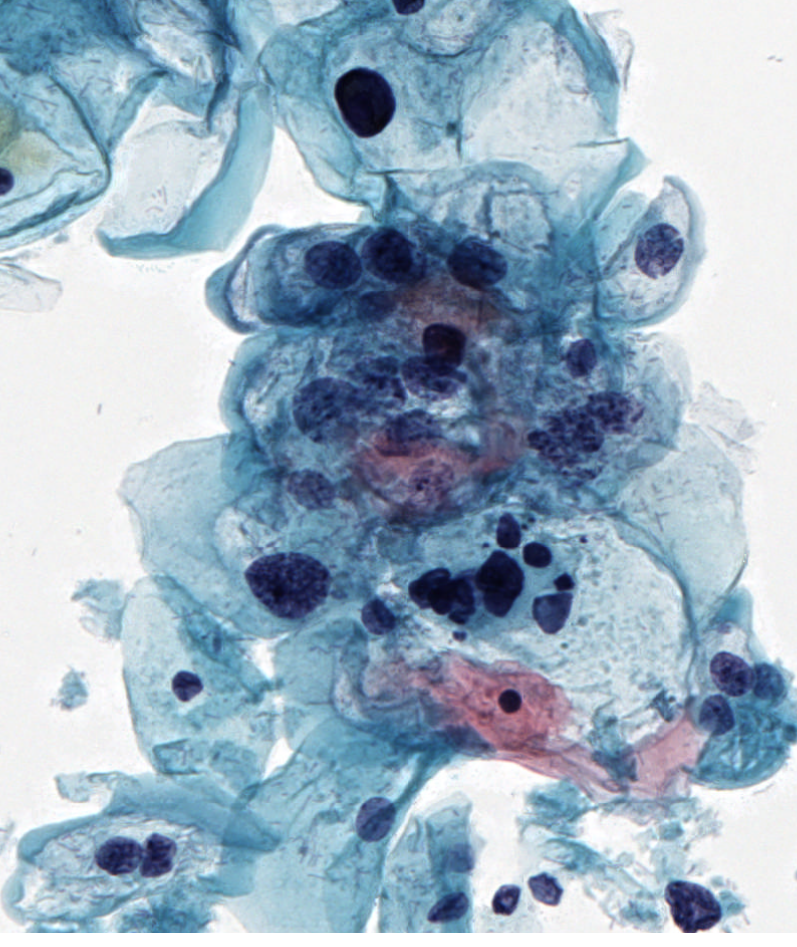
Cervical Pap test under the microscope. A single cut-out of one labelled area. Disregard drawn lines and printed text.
This shows LSIL.